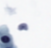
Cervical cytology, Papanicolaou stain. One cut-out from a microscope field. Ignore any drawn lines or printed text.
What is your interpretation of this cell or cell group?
Trichomonas vaginalis. Category: organism.